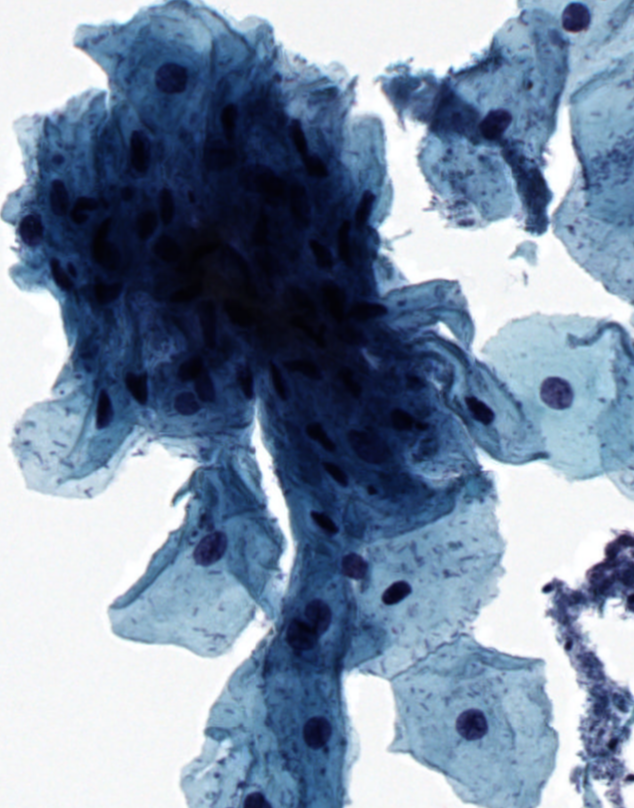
Cervical cytology, Papanicolaou stain.
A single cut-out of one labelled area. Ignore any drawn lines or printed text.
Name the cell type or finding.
Seen here: intermediate squamous cell(s) (category: normal cellular component).